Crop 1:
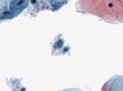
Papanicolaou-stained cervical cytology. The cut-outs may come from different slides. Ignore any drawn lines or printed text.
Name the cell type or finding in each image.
Interpretation: Trichomonas vaginalis.
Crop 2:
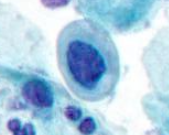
HSIL. Category: epithelial cell abnormality, squamous.
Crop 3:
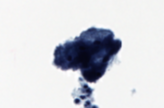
This shows Gardnerella vaginalis.
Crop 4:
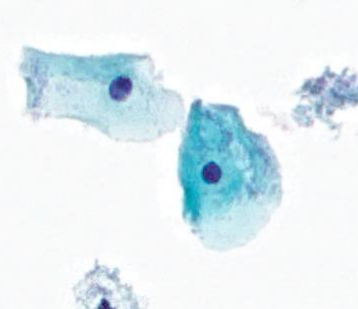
The finding here is Gardnerella vaginalis.
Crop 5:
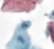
Interpretation: Trichomonas vaginalis.